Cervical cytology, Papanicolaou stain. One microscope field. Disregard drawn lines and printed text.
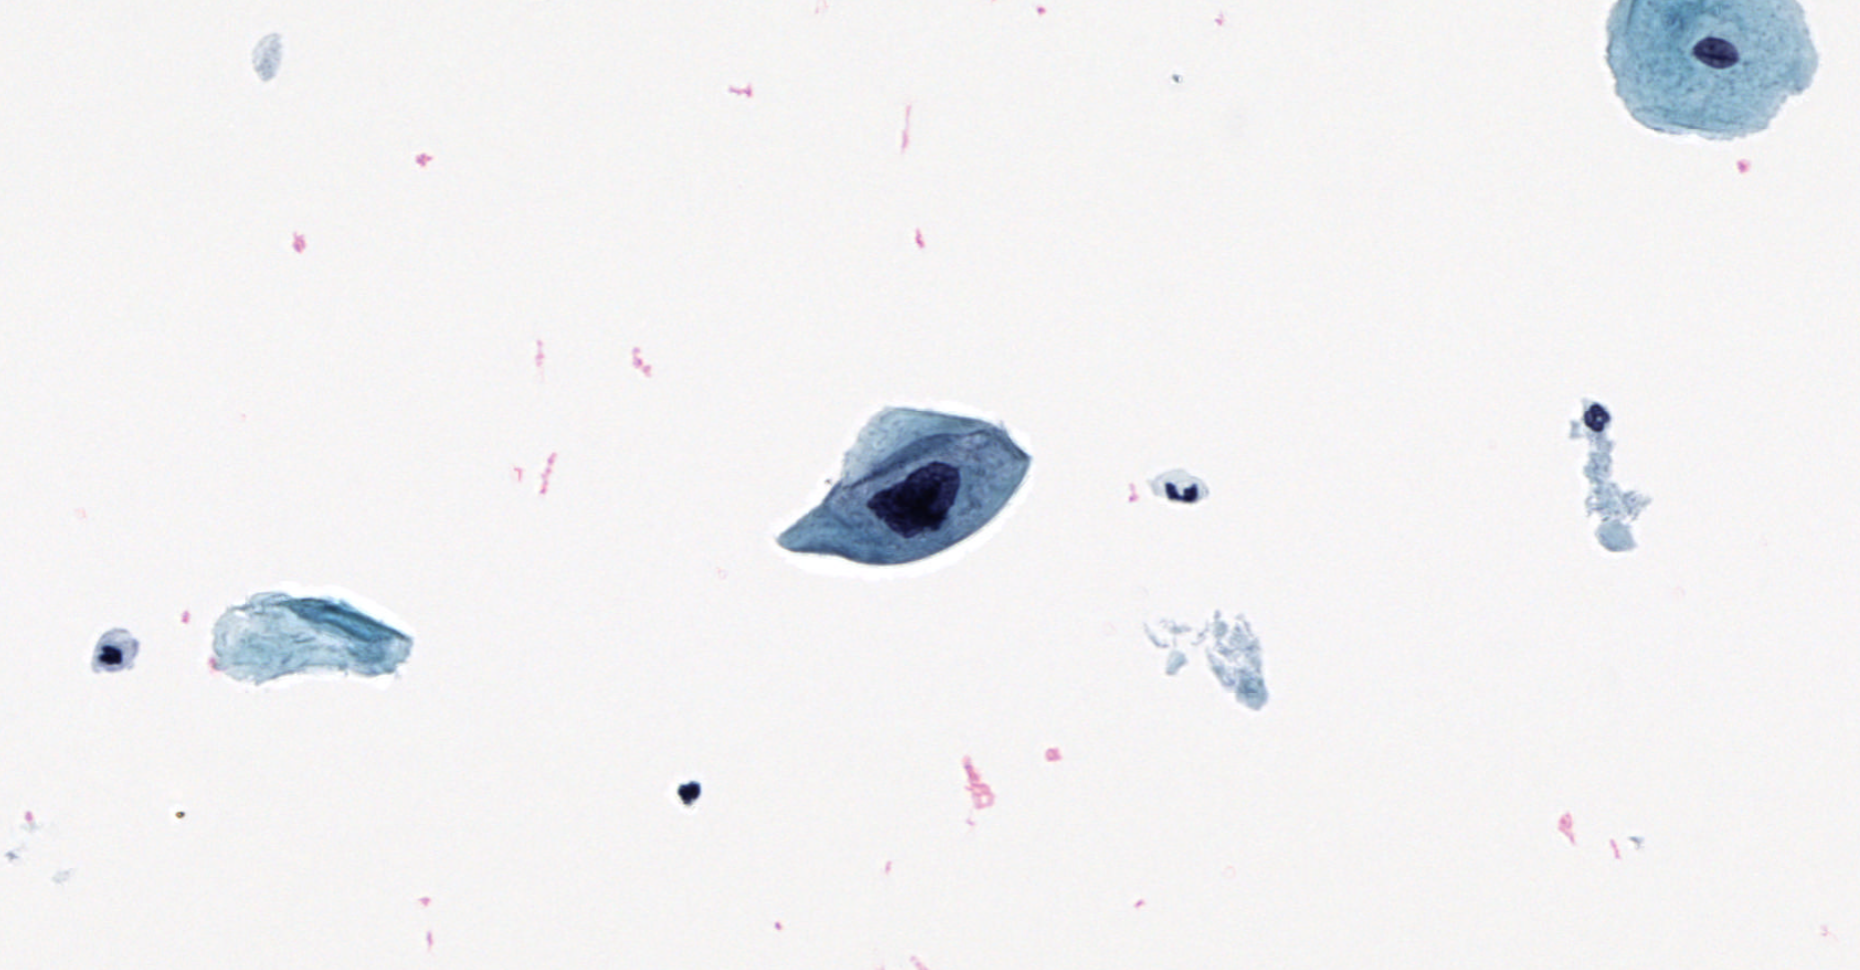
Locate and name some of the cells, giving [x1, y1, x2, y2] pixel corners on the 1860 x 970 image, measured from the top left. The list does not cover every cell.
- [717, 359, 1064, 617]: HSIL